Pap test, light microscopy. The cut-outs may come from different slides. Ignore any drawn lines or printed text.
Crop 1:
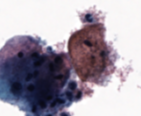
This shows Gardnerella vaginalis.
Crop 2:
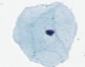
Seen here: superficial squamous cell(s) (category: normal cellular component).